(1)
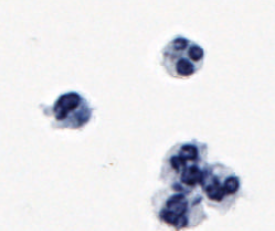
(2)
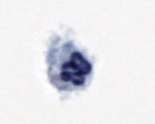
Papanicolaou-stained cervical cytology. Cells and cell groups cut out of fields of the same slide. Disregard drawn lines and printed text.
Image 1: polymorphonuclear neutrophil(s)
Image 2: polymorphonuclear neutrophil(s)